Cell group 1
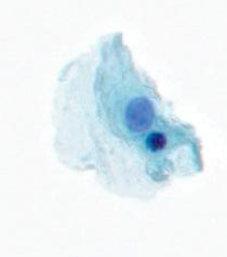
Cervical cytology, Papanicolaou stain.
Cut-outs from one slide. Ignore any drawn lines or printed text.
Interpretation: intermediate squamous cell(s).
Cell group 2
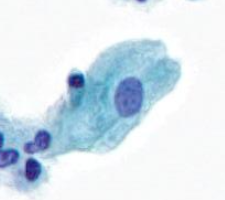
ASC-US.
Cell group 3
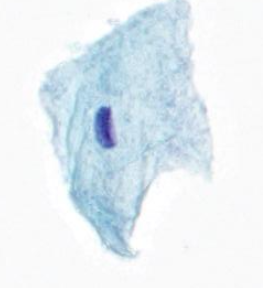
This shows intermediate squamous cell(s).
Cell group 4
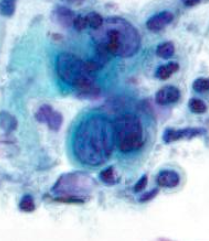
This shows high-grade squamous intraepithelial lesion (HSIL).
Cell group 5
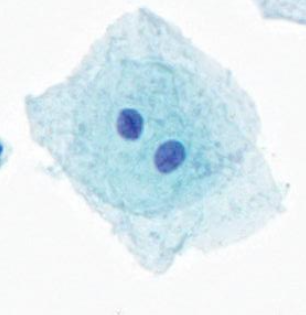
Read as intermediate squamous cell(s).
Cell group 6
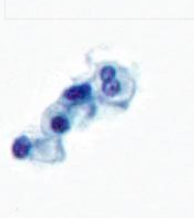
The finding here is neutrophil(s).
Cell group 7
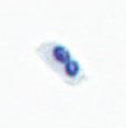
Interpretation: neutrophil(s).
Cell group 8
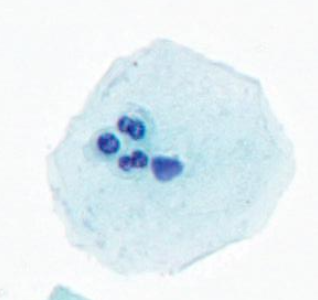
This shows intermediate squamous cell(s).